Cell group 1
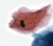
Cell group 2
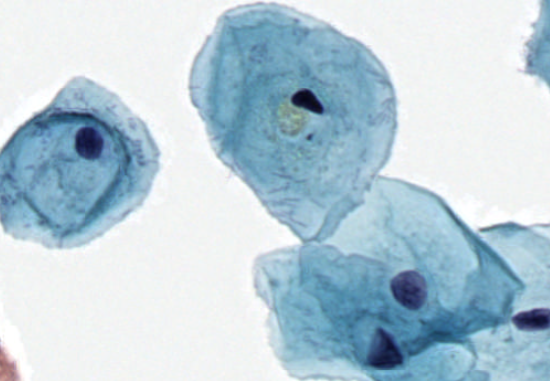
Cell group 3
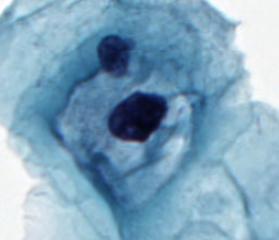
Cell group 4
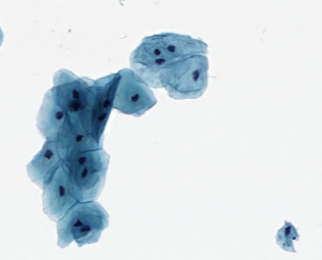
Papanicolaou-stained cervical cytology.
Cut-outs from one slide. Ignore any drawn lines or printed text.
{"cell_group_1": "superficial squamous cell(s)", "cell_group_2": "intermediate squamous cell(s)", "cell_group_3": "LSIL", "cell_group_4": "intermediate squamous cell(s)"}